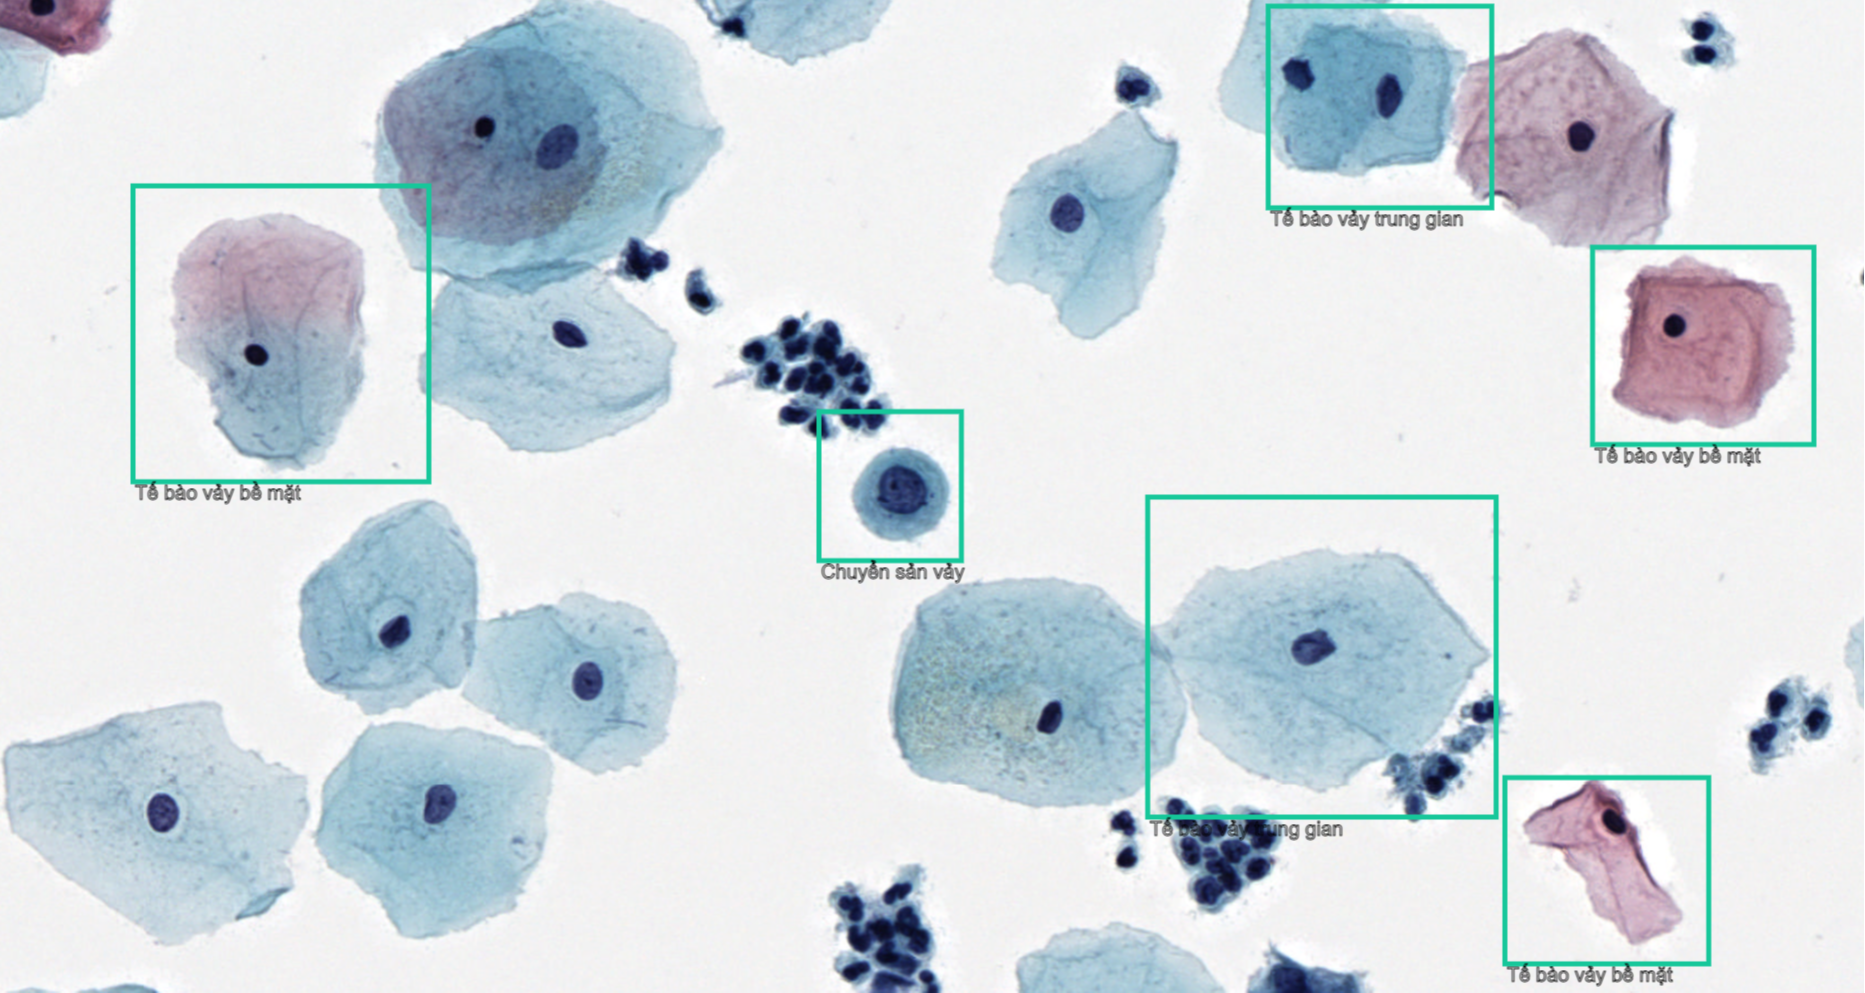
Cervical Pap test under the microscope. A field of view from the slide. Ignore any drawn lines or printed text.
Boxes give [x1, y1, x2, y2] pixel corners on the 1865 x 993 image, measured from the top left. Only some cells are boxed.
- [0, 647, 326, 962]: intermediate squamous cell(s)
- [134, 186, 429, 482]: superficial squamous cell(s)
- [285, 684, 611, 953]: intermediate squamous cell(s)
- [410, 563, 716, 800]: intermediate squamous cell(s)
- [416, 254, 769, 493]: intermediate squamous cell(s)
- [938, 79, 1236, 360]: intermediate squamous cell(s)
- [1148, 498, 1497, 818]: intermediate squamous cell(s)
- [1269, 7, 1492, 208]: intermediate squamous cell(s)
- [1437, 0, 1709, 270]: superficial squamous cell(s)
- [1505, 778, 1709, 964]: superficial squamous cell(s)
- [1593, 248, 1814, 445]: superficial squamous cell(s)